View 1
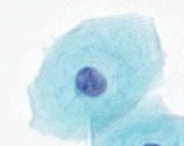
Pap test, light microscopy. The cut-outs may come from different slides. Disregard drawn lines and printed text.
The finding here is intermediate squamous cell(s).
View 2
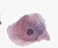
Superficial squamous cell(s). Category: normal cellular component.
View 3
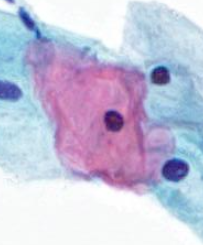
Superficial squamous cell(s). Category: normal cellular component.
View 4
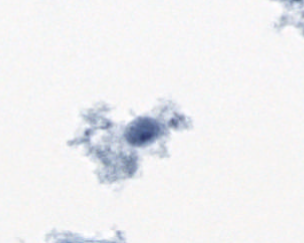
Interpretation: Trichomonas vaginalis.
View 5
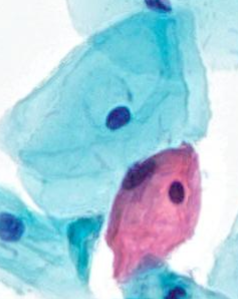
Seen here: superficial squamous cell(s) (category: normal cellular component).